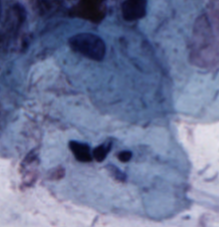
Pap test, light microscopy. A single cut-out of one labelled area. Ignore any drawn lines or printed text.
This shows intermediate squamous cell(s).